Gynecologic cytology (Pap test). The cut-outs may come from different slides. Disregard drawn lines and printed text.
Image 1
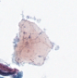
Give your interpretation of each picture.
Seen here: keratotic change (category: non-neoplastic finding).
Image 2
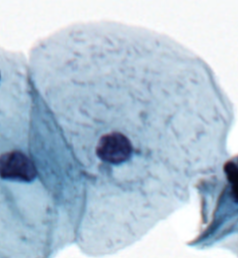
Intermediate squamous cell(s). Category: normal cellular component.
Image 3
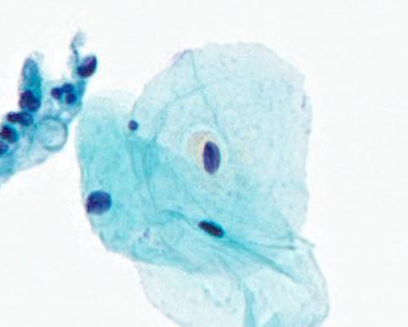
Seen here: intermediate squamous cell(s) (category: normal cellular component).
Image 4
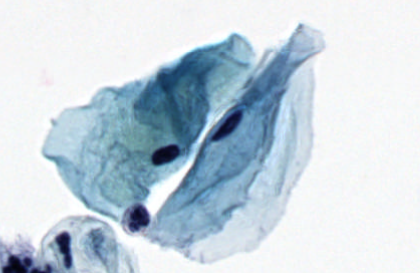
Superficial squamous cell(s). Category: normal cellular component.